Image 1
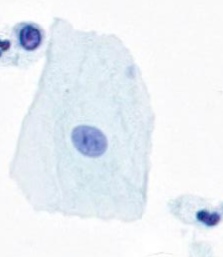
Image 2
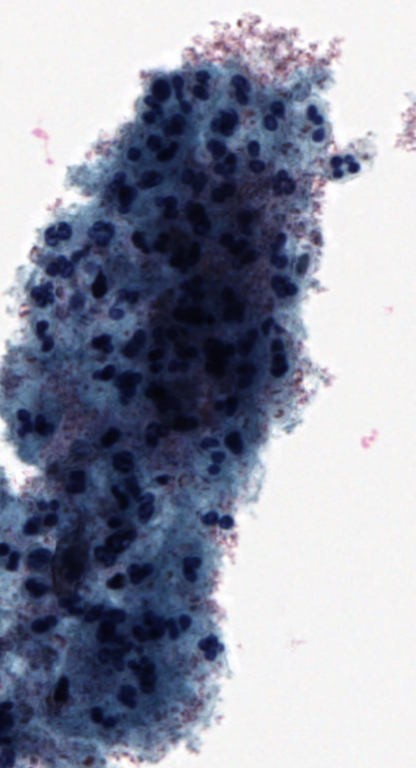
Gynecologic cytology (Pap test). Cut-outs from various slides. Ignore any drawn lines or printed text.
Image 1: intermediate squamous cell(s)
Image 2: polymorphonuclear neutrophil(s)